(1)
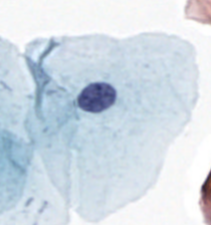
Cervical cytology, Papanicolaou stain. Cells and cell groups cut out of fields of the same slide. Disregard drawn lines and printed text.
Finding: intermediate squamous cell(s)
Category: normal cellular component
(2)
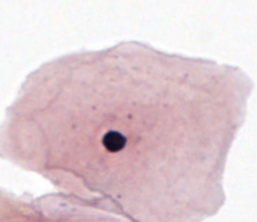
Finding: superficial squamous cell(s)
Category: normal cellular component
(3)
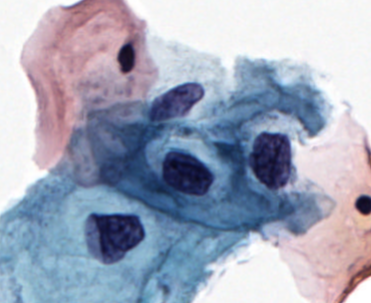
Finding: low-grade squamous intraepithelial lesion (LSIL)
Category: epithelial cell abnormality, squamous
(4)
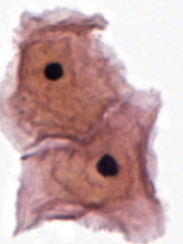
Finding: superficial squamous cell(s)
Category: normal cellular component